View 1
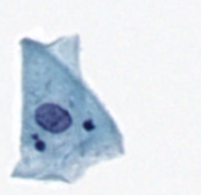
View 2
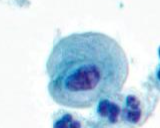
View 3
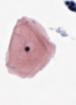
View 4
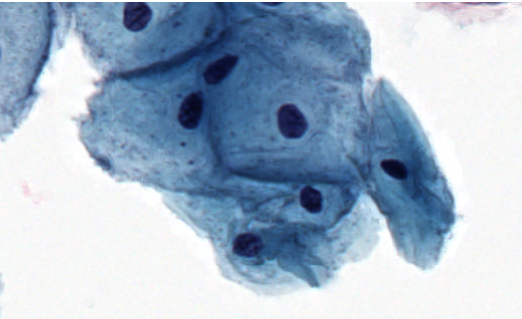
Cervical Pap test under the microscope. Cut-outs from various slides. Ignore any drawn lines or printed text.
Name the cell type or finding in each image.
View 1: intermediate squamous cell(s)
View 2: squamous metaplasia
View 3: superficial squamous cell(s)
View 4: intermediate squamous cell(s)